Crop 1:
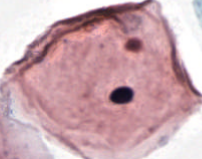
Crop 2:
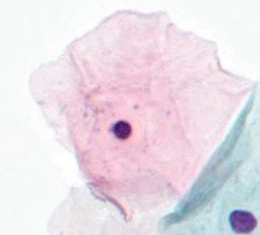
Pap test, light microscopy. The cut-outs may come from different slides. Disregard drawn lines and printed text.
Crop 1: superficial squamous cell(s)
Crop 2: superficial squamous cell(s)